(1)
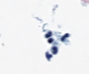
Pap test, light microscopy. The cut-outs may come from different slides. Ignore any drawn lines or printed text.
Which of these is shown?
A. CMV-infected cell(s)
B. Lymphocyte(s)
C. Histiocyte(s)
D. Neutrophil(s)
D. Neutrophil(s)
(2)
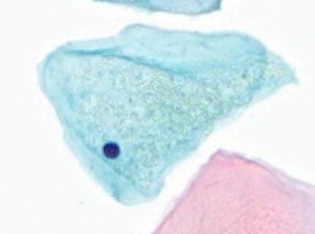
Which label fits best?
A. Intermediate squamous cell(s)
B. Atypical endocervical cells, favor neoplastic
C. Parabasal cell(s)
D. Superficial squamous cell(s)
D. Superficial squamous cell(s)
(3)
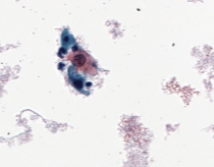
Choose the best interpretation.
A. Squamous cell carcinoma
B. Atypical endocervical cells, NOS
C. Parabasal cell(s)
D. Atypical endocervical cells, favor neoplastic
A. Squamous cell carcinoma